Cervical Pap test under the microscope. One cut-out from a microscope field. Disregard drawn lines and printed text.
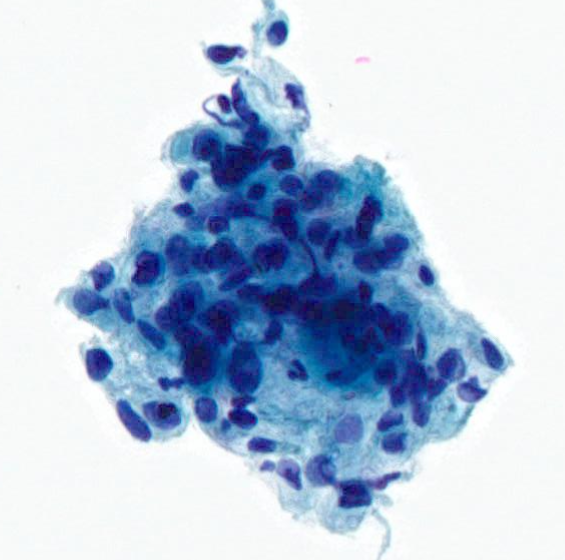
Atypical endocervical cells, favor neoplastic.